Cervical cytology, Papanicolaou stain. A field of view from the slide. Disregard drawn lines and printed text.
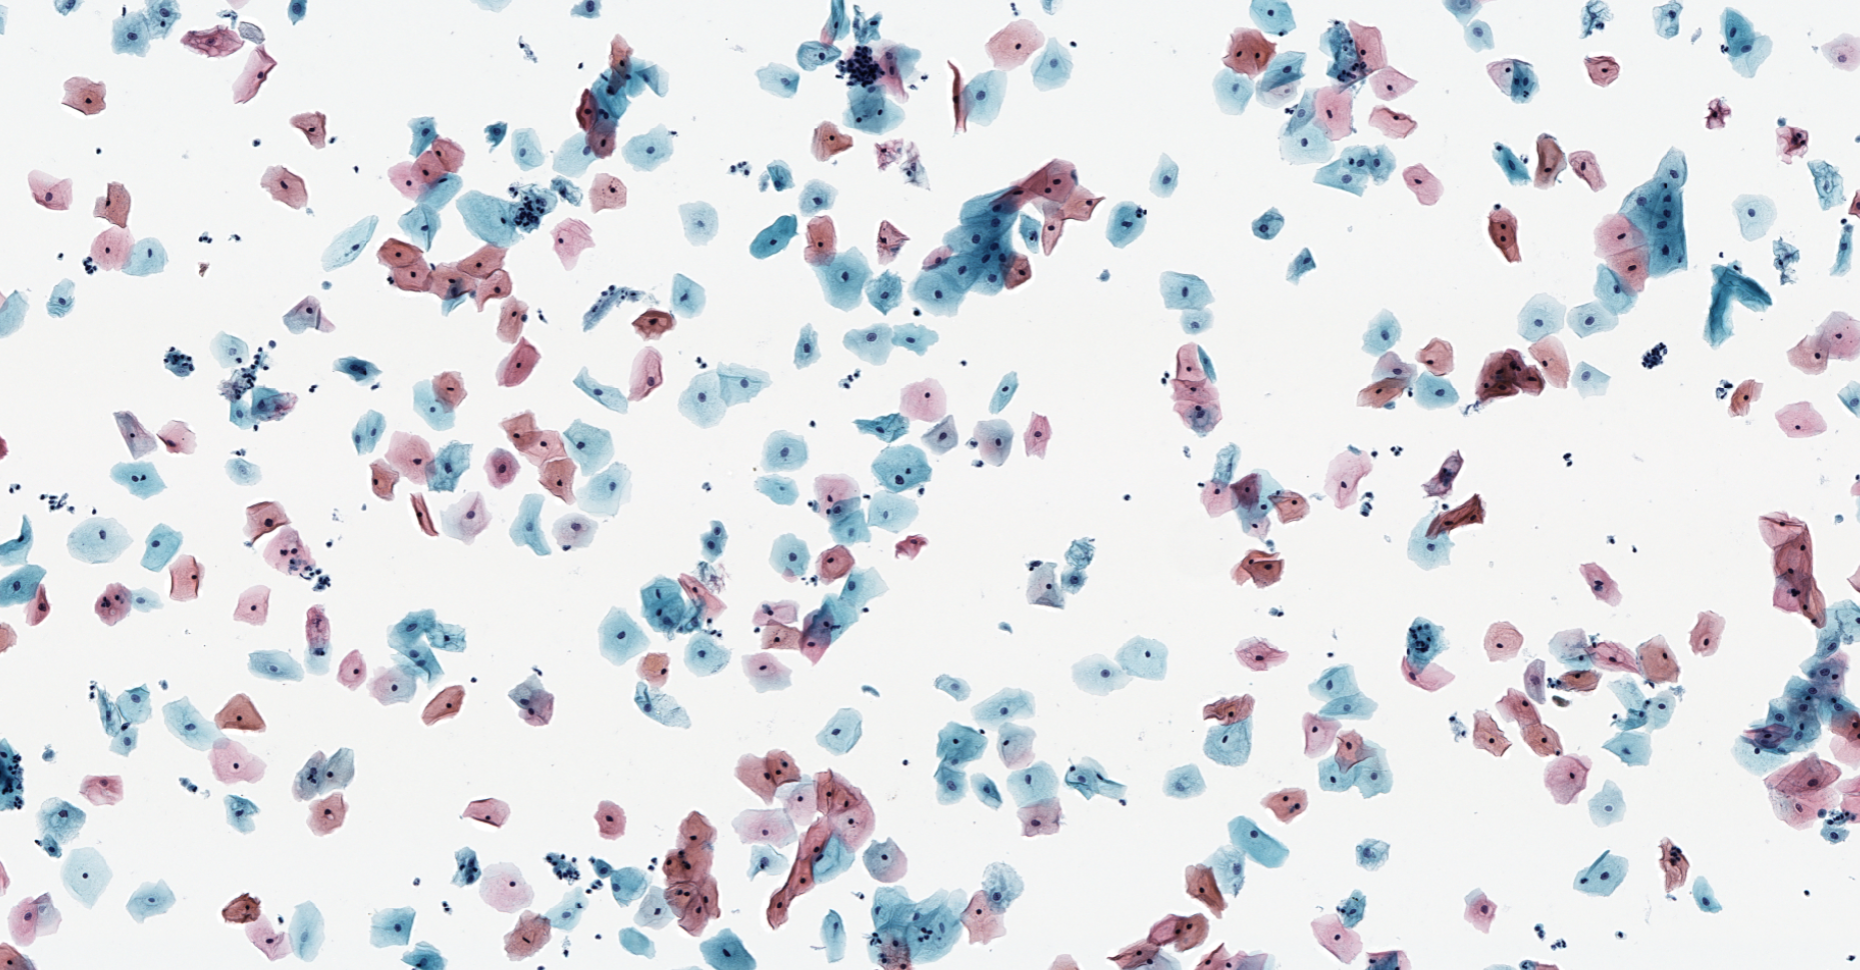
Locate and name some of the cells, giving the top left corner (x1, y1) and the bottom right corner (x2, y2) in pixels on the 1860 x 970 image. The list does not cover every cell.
- x1=851, y1=418, x2=1002, y2=572: intermediate squamous cell(s)